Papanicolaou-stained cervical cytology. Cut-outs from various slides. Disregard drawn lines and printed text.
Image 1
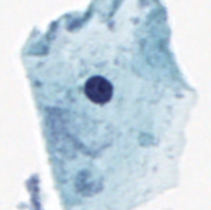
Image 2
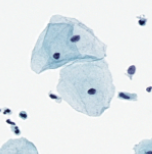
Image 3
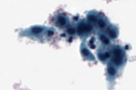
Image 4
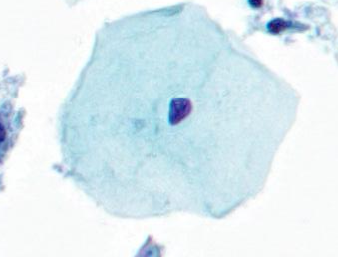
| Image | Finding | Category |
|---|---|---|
| 1 | intermediate squamous cell(s) | normal cellular component |
| 2 | intermediate squamous cell(s) | normal cellular component |
| 3 | squamous metaplasia | non-neoplastic finding |
| 4 | superficial squamous cell(s) | normal cellular component |